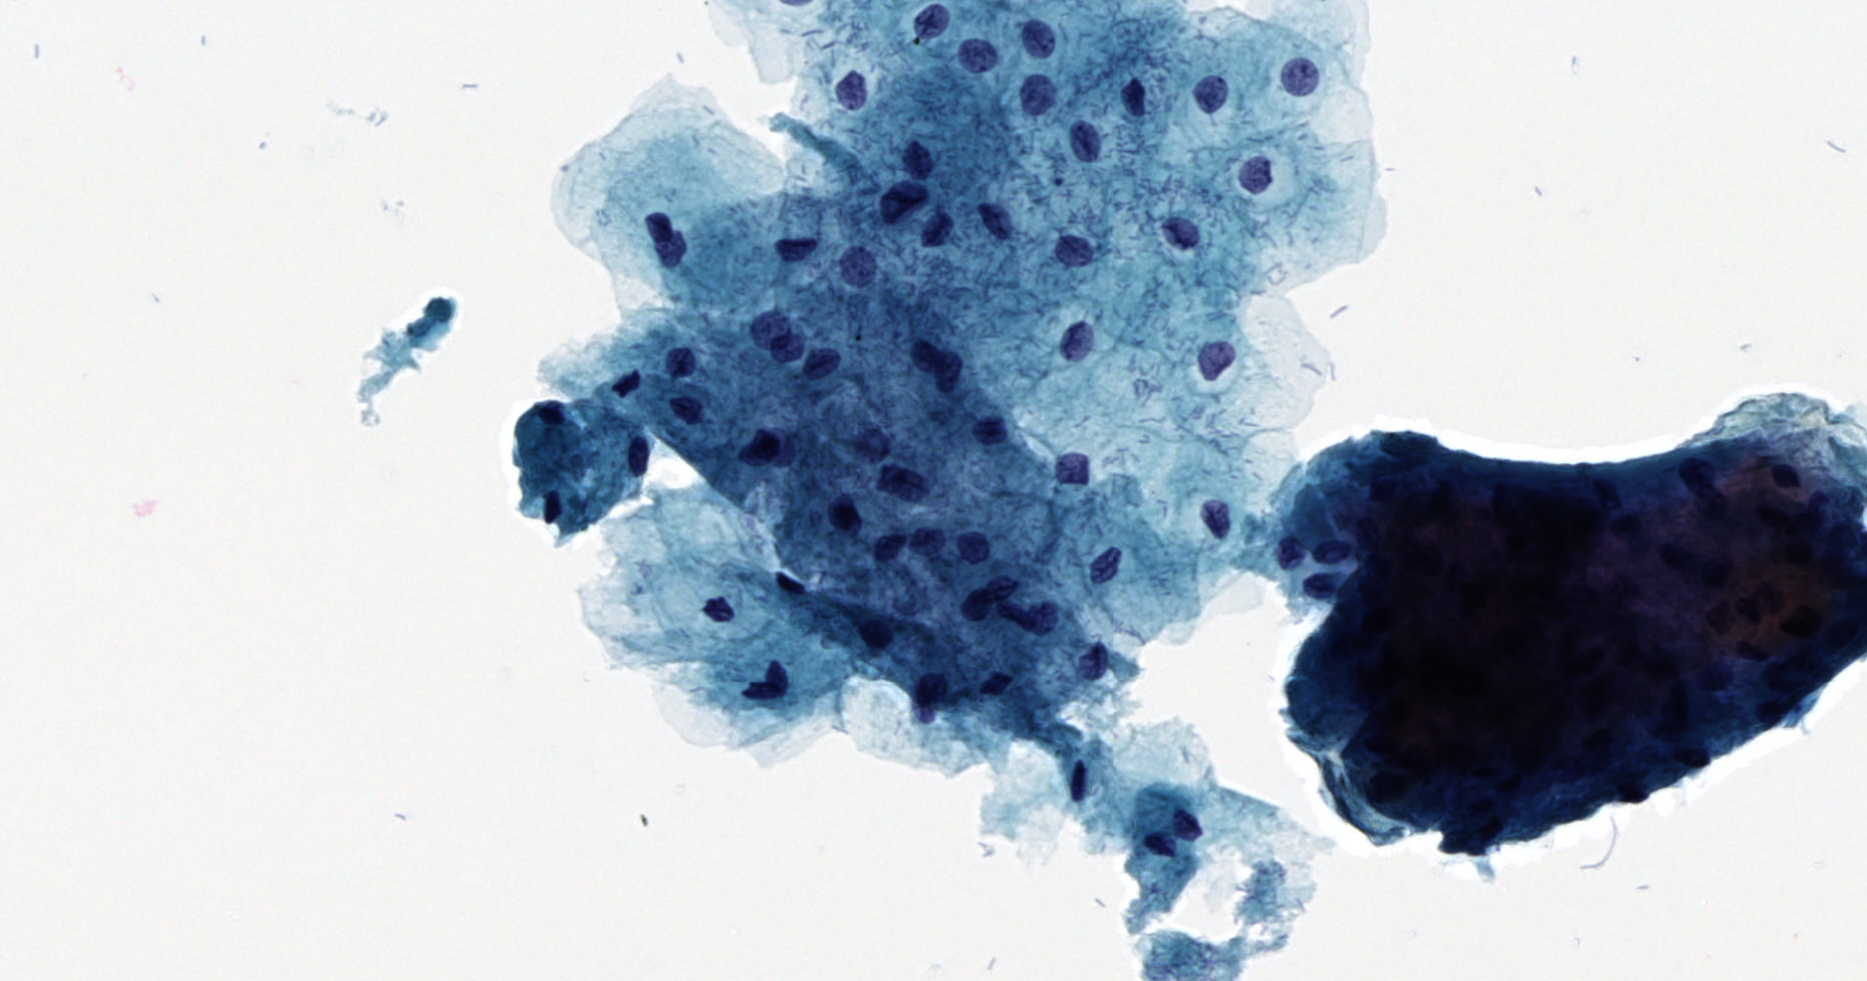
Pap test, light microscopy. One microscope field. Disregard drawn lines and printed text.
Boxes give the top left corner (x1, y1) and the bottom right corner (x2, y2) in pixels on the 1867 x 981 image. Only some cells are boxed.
- x1=534, y1=48, x2=814, y2=339: intermediate squamous cell(s)